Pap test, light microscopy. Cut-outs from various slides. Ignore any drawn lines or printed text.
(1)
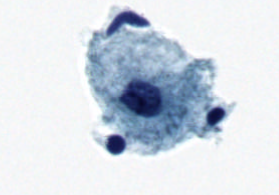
Shift in flora suggestive of bacterial vaginosis. Category: organism.
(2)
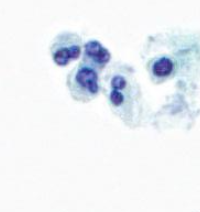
Interpretation: polymorphonuclear neutrophil(s).
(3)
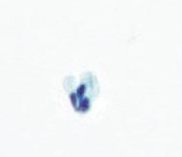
Interpretation: polymorphonuclear neutrophil(s).
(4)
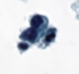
Interpretation: adenocarcinoma in situ.
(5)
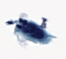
High-grade squamous intraepithelial lesion (HSIL). Category: epithelial cell abnormality, squamous.